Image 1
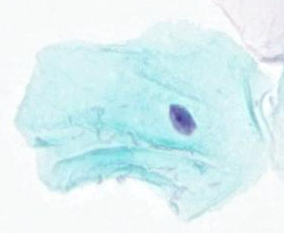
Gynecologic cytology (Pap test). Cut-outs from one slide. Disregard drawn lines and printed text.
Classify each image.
Read as intermediate squamous cell(s).
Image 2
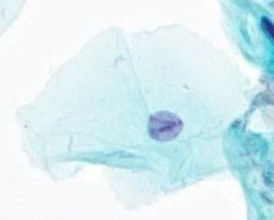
Intermediate squamous cell(s).
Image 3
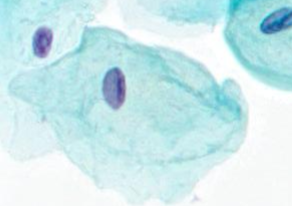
Intermediate squamous cell(s).
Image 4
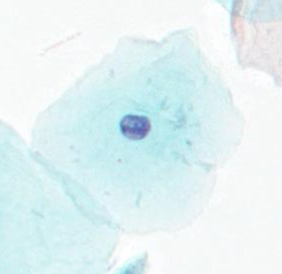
The finding here is intermediate squamous cell(s).
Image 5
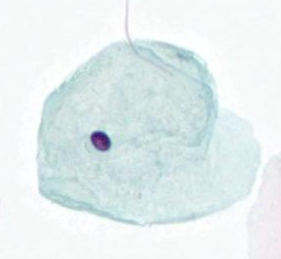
This shows superficial squamous cell(s).